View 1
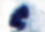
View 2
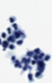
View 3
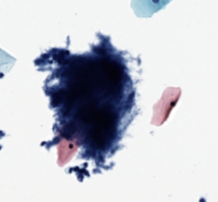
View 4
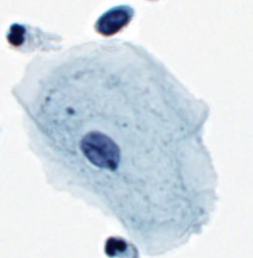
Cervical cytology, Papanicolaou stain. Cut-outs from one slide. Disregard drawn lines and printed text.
View 1: neutrophil(s)
View 2: neutrophil(s)
View 3: Actinomyces spp.
View 4: intermediate squamous cell(s)